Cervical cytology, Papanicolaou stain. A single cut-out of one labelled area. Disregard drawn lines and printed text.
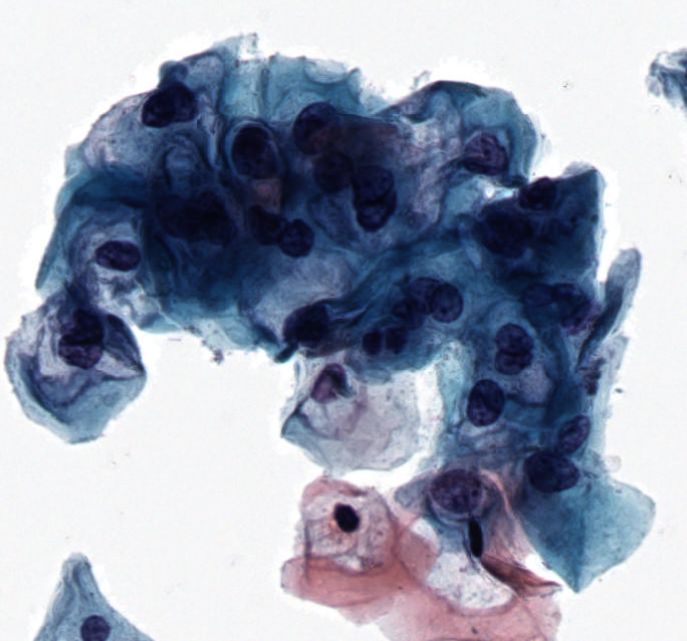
{"finding": "LSIL", "category": "epithelial cell abnormality, squamous"}